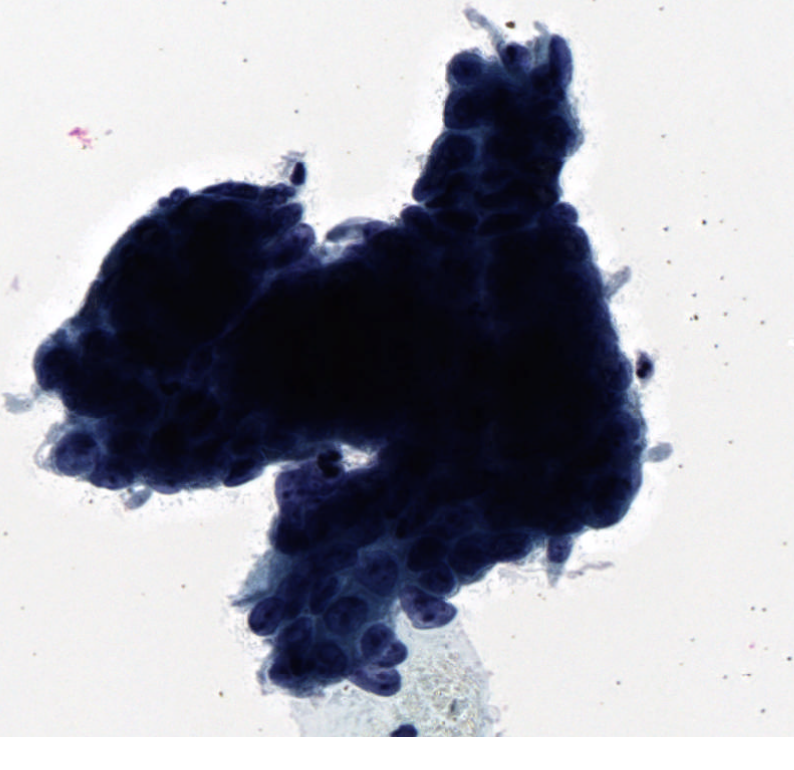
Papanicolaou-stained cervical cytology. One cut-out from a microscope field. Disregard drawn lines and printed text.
{"finding": "atypical glandular cells, favor neoplastic", "category": "epithelial cell abnormality, glandular"}